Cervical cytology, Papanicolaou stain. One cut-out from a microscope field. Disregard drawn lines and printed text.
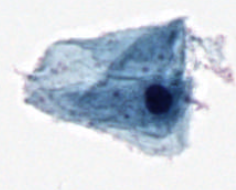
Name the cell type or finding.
Interpretation: intermediate squamous cell(s).